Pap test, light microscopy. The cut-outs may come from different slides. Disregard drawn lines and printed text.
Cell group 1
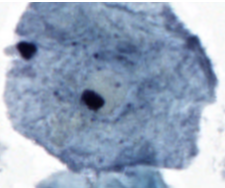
Seen here: intermediate squamous cell(s) (category: normal cellular component).
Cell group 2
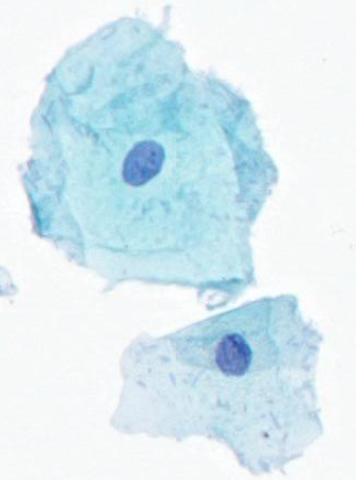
Seen here: intermediate squamous cell(s) (category: normal cellular component).
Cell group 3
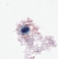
Neutrophil(s).
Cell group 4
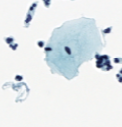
Seen here: superficial squamous cell(s) (category: normal cellular component).
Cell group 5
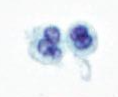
The finding here is neutrophil(s).